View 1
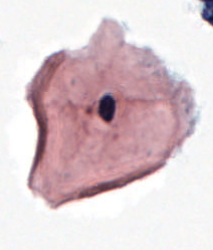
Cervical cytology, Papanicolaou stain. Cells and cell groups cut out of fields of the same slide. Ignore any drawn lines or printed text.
{"finding": "superficial squamous cell(s)", "category": "normal cellular component"}
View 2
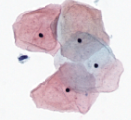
{"finding": "superficial squamous cell(s)", "category": "normal cellular component"}
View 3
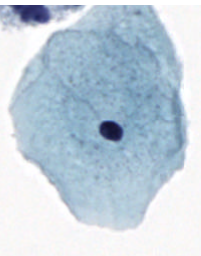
{"finding": "superficial squamous cell(s)", "category": "normal cellular component"}
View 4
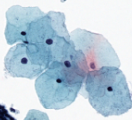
{"finding": "superficial squamous cell(s)", "category": "normal cellular component"}